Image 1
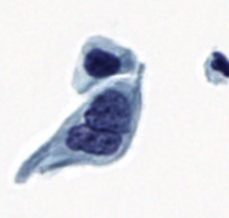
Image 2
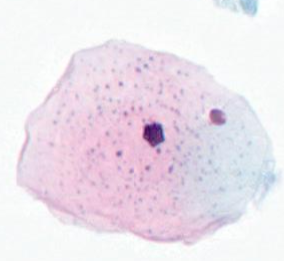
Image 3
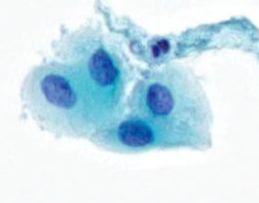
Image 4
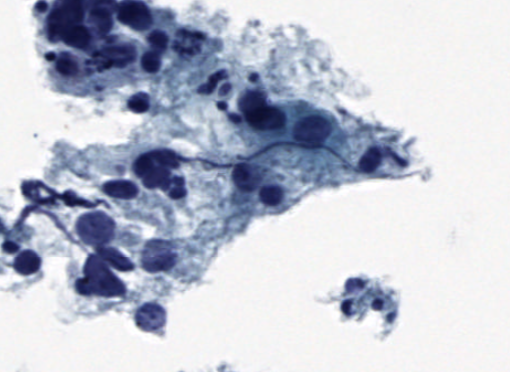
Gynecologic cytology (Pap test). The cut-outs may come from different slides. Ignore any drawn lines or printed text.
Image 1: ASC-H
Image 2: superficial squamous cell(s)
Image 3: parabasal cell(s)
Image 4: endocervical glandular cell(s)